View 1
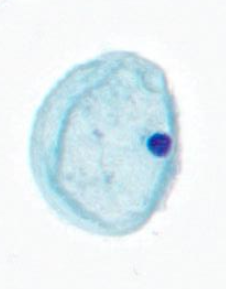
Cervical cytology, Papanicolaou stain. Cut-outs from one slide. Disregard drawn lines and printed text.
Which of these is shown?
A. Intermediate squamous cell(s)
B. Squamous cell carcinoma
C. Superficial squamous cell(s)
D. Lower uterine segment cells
C. Superficial squamous cell(s)
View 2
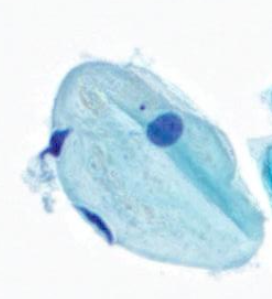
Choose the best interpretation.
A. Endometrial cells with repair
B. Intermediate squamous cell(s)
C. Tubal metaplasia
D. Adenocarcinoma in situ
B. Intermediate squamous cell(s)